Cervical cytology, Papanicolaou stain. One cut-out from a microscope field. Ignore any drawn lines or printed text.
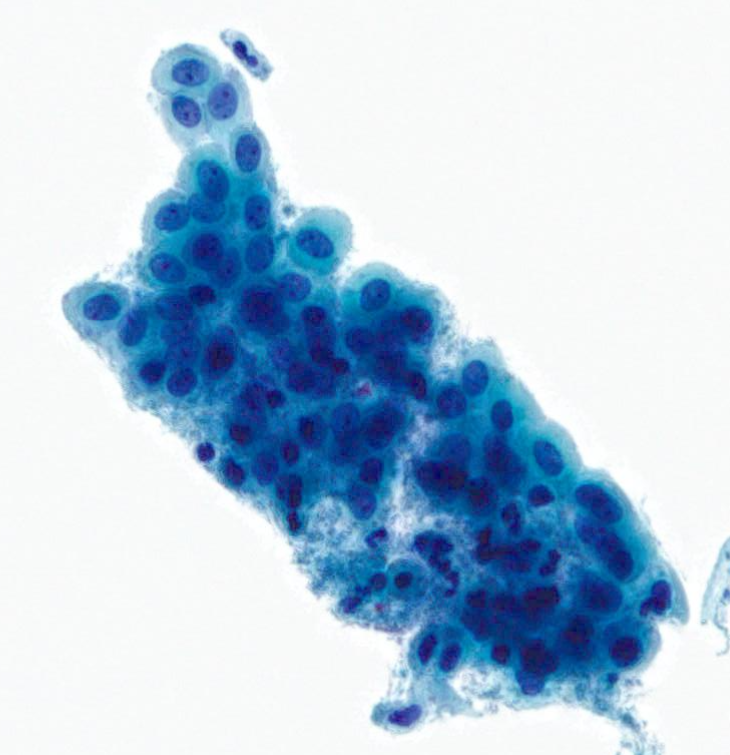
The finding here is squamous metaplasia.